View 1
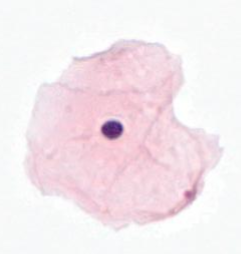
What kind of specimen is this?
Papanicolaou-stained cervical cytology.
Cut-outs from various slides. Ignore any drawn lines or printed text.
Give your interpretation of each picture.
Interpretation: superficial squamous cell(s).
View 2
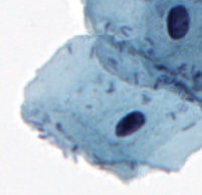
This shows superficial squamous cell(s).
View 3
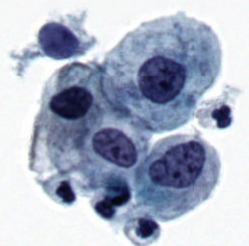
The finding here is LSIL.
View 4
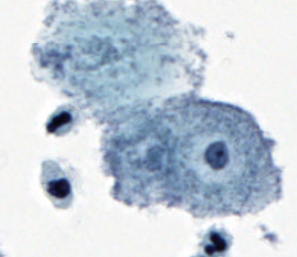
Gardnerella vaginalis.